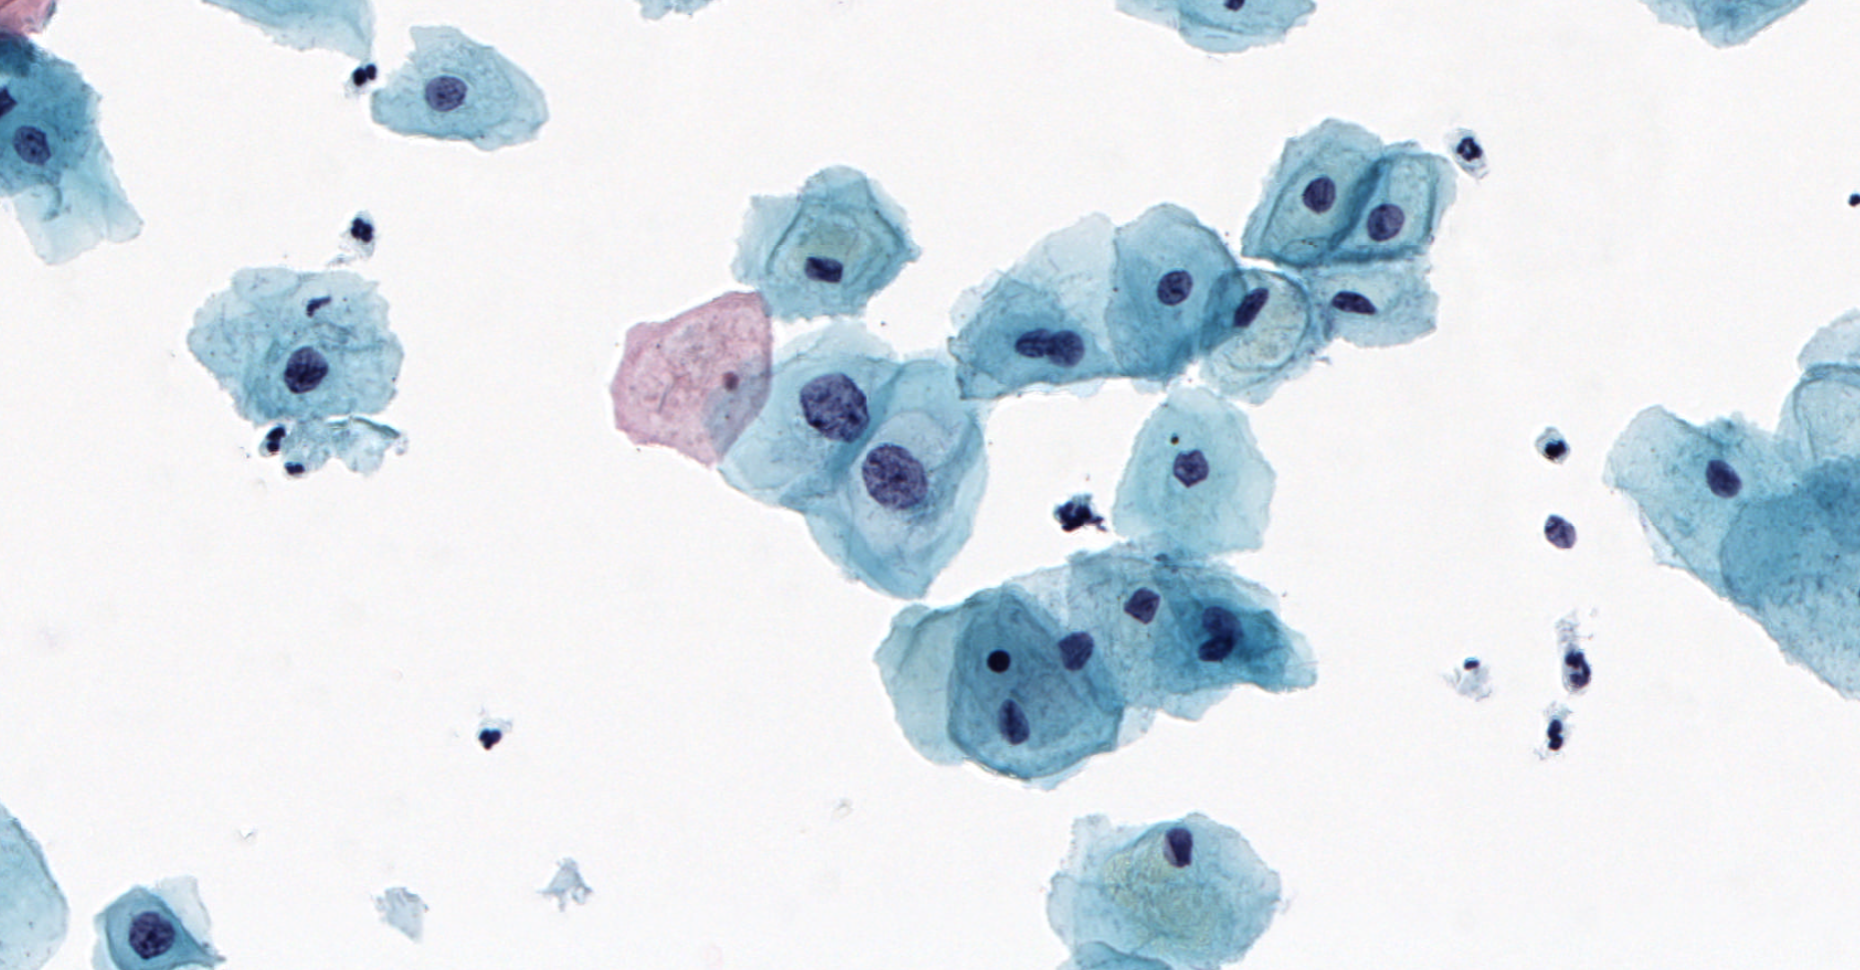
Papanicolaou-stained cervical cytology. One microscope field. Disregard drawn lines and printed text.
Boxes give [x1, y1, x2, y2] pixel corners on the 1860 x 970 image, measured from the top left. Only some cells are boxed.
1. Intermediate squamous cell(s): [308, 0, 686, 158]
2. Low-grade squamous intraepithelial lesion (LSIL): [677, 315, 1016, 608]
3. Intermediate squamous cell(s): [1060, 177, 1289, 381]